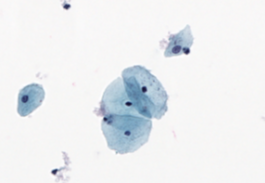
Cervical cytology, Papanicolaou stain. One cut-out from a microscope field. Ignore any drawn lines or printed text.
Seen here: intermediate squamous cell(s) (category: normal cellular component).